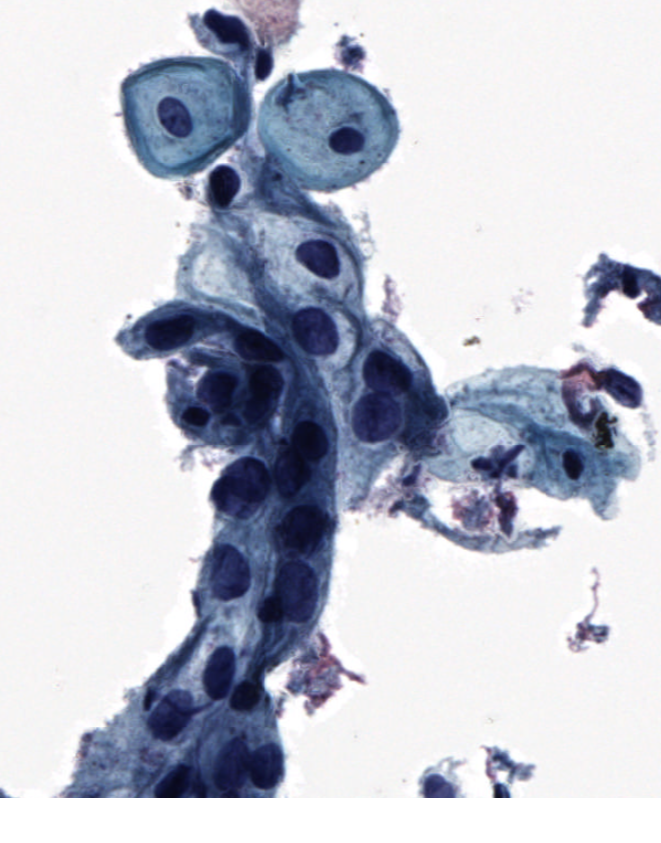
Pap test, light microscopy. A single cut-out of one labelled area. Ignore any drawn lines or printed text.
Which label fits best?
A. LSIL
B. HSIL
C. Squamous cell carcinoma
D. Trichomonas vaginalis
A. LSIL